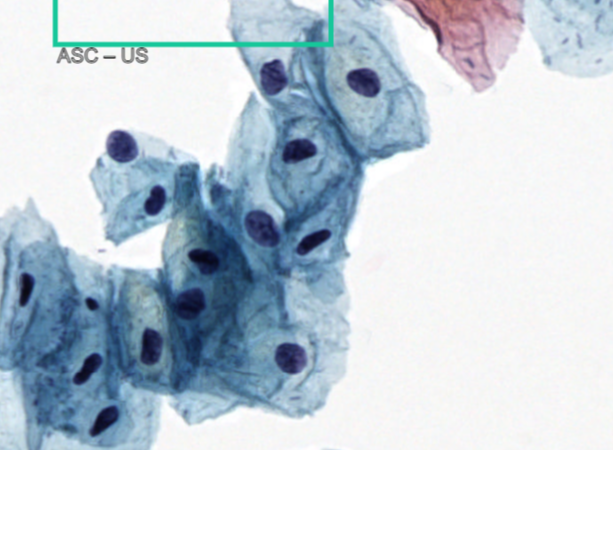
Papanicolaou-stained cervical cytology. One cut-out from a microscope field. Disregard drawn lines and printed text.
{"finding": "intermediate squamous cell(s)", "category": "normal cellular component"}